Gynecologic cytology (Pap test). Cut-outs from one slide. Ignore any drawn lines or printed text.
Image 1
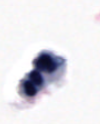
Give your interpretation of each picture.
Interpretation: polymorphonuclear neutrophil(s).
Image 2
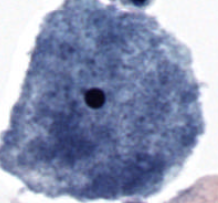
Gardnerella vaginalis (shift in flora suggestive of bacterial vaginosis).
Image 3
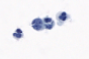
Polymorphonuclear neutrophil(s).
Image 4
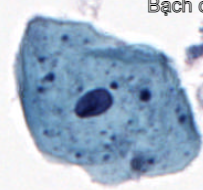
This shows intermediate squamous cell(s).